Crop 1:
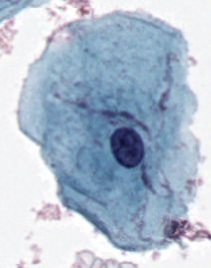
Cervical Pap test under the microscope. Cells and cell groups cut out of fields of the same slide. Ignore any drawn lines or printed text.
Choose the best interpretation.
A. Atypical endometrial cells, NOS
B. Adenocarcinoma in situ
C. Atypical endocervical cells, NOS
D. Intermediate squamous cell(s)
D. Intermediate squamous cell(s)
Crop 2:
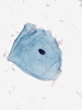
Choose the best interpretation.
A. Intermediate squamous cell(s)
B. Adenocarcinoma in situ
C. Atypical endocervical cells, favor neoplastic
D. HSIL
A. Intermediate squamous cell(s)
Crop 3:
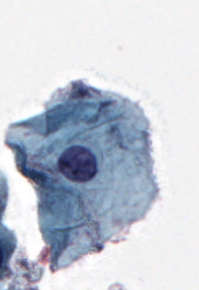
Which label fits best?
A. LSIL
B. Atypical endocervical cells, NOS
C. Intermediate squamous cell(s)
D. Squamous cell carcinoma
C. Intermediate squamous cell(s)